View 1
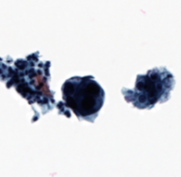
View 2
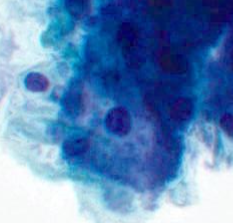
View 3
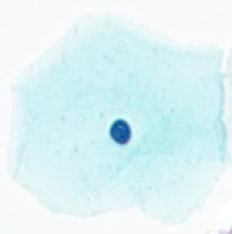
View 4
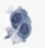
Cervical Pap test under the microscope.
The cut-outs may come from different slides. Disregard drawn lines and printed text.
View 1: LSIL
View 2: Gardnerella vaginalis
View 3: superficial squamous cell(s)
View 4: parabasal cell(s)